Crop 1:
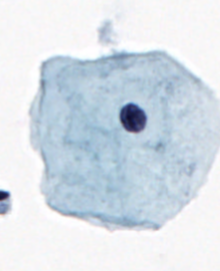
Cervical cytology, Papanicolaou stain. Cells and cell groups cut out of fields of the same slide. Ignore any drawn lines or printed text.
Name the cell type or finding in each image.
The finding here is intermediate squamous cell(s).
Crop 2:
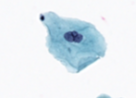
Interpretation: ASC-US.
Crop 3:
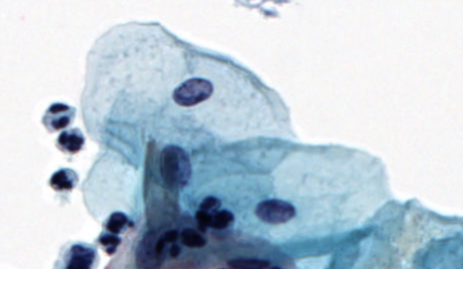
Intermediate squamous cell(s).
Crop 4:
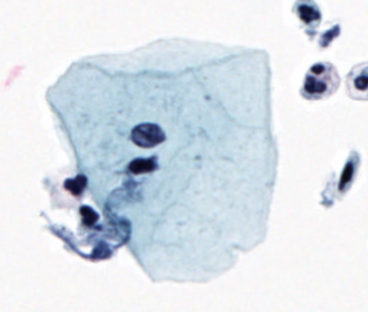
Intermediate squamous cell(s). Category: normal cellular component.
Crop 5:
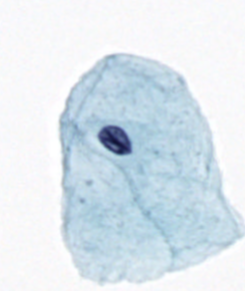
Intermediate squamous cell(s). Category: normal cellular component.
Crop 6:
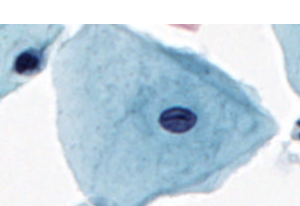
This shows intermediate squamous cell(s).
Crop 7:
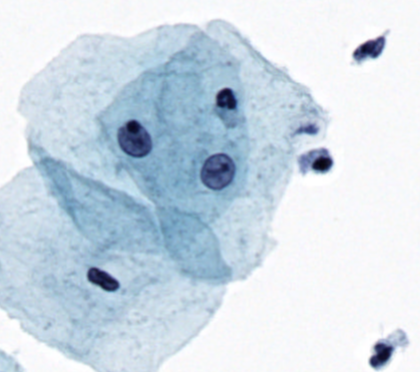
The finding here is intermediate squamous cell(s).
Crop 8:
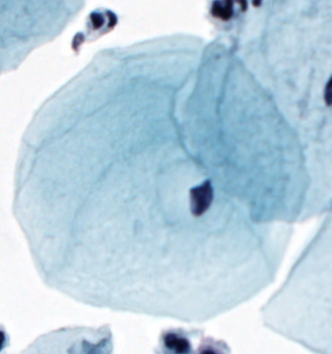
Seen here: superficial squamous cell(s) (category: normal cellular component).